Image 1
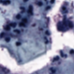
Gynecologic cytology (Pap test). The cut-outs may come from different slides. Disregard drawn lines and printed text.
The finding here is Gardnerella vaginalis.
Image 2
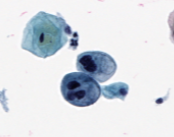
HSIL.
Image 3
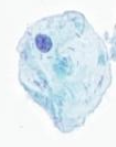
Read as intermediate squamous cell(s).
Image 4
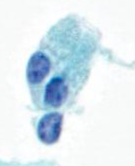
Interpretation: endocervical cell(s).
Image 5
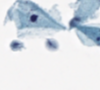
Seen here: Trichomonas vaginalis (category: organism).
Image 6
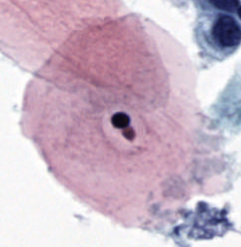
Superficial squamous cell(s).